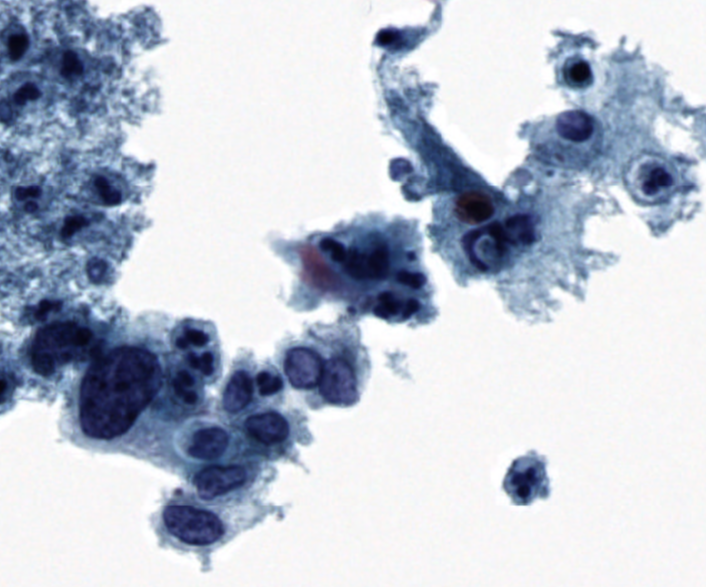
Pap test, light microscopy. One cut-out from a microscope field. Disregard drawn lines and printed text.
{"finding": "HSIL", "category": "epithelial cell abnormality, squamous"}